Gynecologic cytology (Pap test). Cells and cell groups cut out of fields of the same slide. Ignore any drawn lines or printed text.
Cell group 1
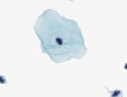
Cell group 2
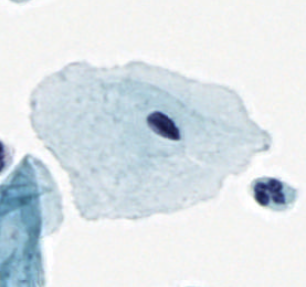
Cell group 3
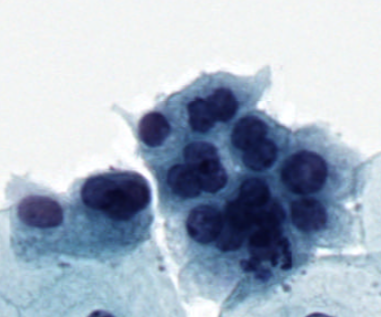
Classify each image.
Cell group 1: superficial squamous cell(s)
Cell group 2: intermediate squamous cell(s)
Cell group 3: endocervical glandular cell(s)